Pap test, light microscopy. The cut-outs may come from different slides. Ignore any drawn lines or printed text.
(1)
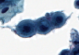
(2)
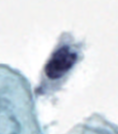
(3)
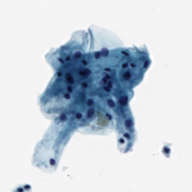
Image 1: parabasal cell(s)
Image 2: endocervical glandular cell(s)
Image 3: intermediate squamous cell(s)